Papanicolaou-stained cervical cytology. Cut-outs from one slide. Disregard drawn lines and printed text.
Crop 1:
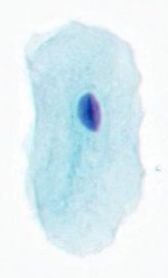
Read as intermediate squamous cell(s).
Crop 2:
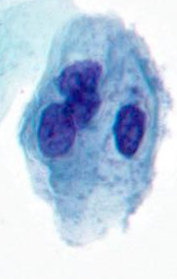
The finding here is LSIL.
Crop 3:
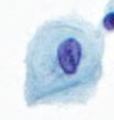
Read as atypical squamous cells of undetermined significance (ASC-US).
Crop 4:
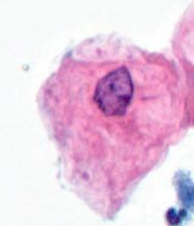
Atypical squamous cells of undetermined significance (ASC-US).